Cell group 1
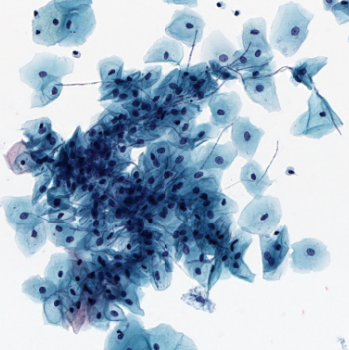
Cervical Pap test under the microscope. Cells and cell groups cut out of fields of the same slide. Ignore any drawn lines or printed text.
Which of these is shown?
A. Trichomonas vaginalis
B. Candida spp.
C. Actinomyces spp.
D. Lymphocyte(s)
B. Candida spp.
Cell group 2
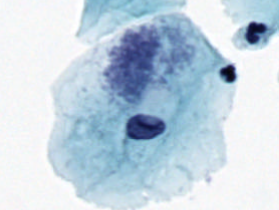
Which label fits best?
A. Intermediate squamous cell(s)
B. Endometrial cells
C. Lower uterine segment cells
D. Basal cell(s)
A. Intermediate squamous cell(s)
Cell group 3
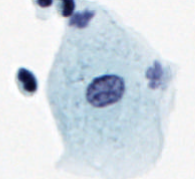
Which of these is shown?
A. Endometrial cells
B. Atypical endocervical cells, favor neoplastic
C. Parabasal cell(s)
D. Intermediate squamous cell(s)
D. Intermediate squamous cell(s)